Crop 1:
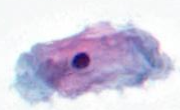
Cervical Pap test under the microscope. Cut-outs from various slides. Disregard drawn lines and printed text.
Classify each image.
Interpretation: superficial squamous cell(s).
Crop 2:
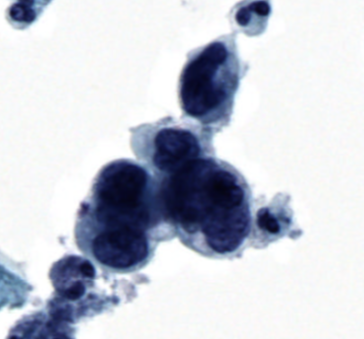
The finding here is ASC-H.
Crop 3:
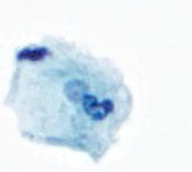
Read as superficial squamous cell(s).
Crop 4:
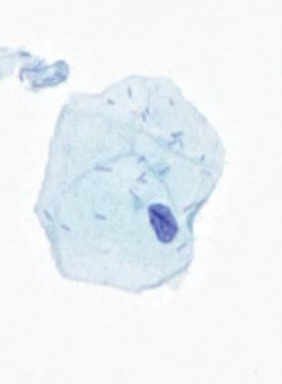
This shows intermediate squamous cell(s).
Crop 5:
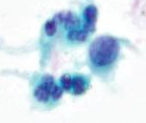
This shows polymorphonuclear neutrophil(s).
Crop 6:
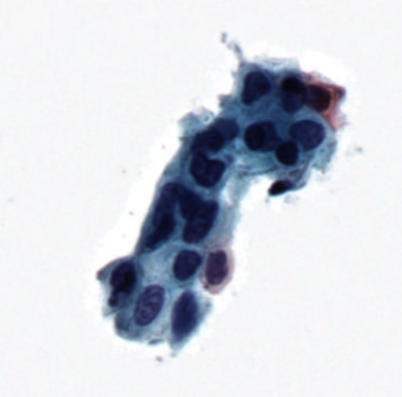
The finding here is high-grade squamous intraepithelial lesion (HSIL).